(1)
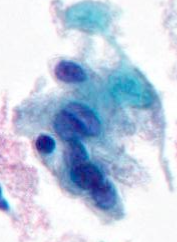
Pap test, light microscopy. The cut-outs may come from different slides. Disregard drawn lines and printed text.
This shows squamous metaplasia.
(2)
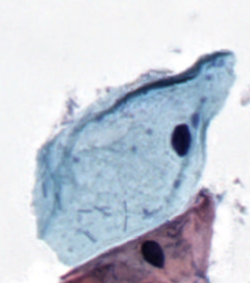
Intermediate squamous cell(s).
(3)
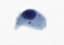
Atypical squamous cells, cannot exclude HSIL (ASC-H). Category: epithelial cell abnormality, squamous.
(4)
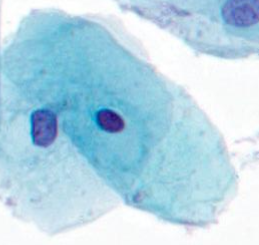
Intermediate squamous cell(s).
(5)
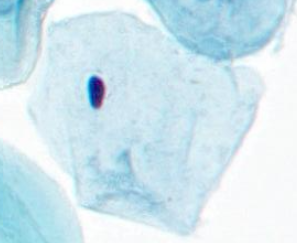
Superficial squamous cell(s). Category: normal cellular component.
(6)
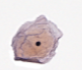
Seen here: superficial squamous cell(s) (category: normal cellular component).
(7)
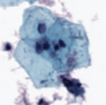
Seen here: intermediate squamous cell(s) (category: normal cellular component).
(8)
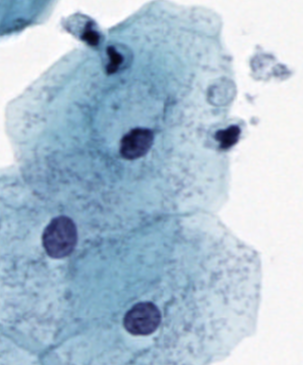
Seen here: intermediate squamous cell(s) (category: normal cellular component).